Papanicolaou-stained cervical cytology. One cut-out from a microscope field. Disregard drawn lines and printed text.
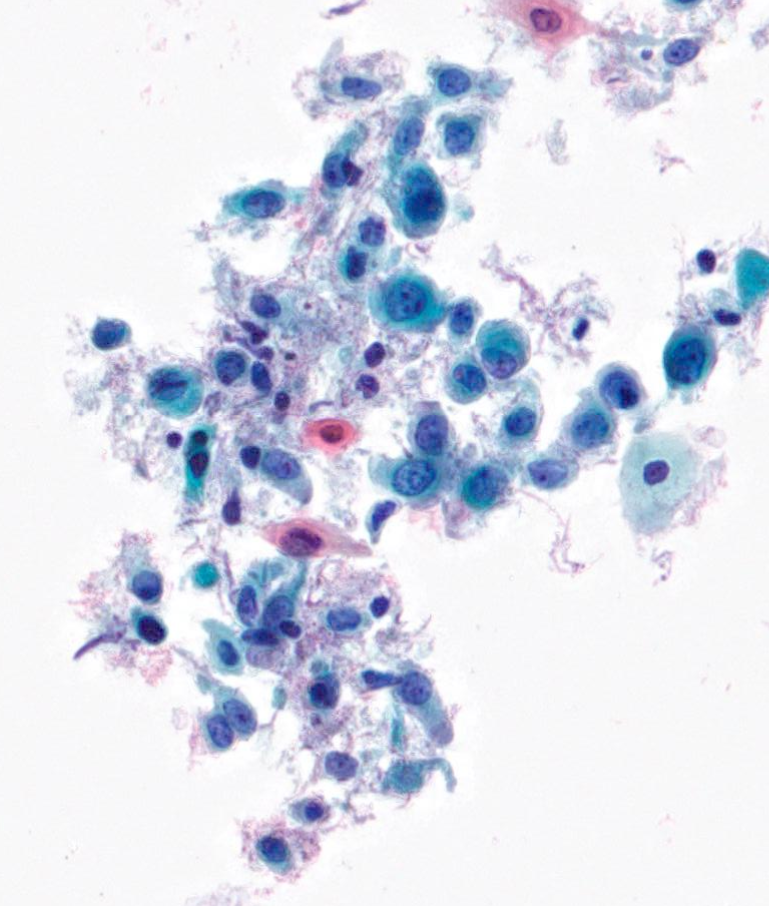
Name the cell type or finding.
This shows squamous cell carcinoma.